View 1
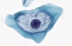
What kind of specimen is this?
Cervical cytology, Papanicolaou stain.
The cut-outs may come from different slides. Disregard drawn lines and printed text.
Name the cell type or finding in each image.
Interpretation: low-grade squamous intraepithelial lesion (LSIL).
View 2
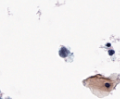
Interpretation: Trichomonas vaginalis.
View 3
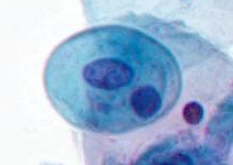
The finding here is atypical squamous cells, cannot exclude HSIL (ASC-H).
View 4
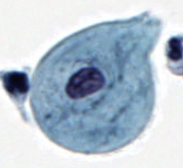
The finding here is intermediate squamous cell(s).